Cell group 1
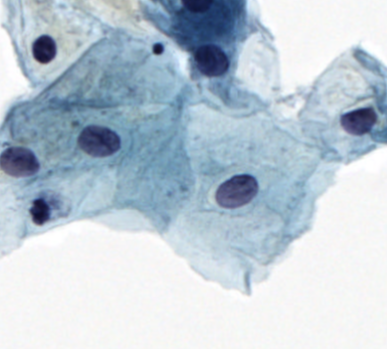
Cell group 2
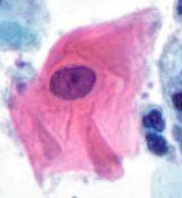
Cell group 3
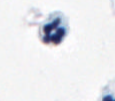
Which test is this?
Cervical cytology, Papanicolaou stain.
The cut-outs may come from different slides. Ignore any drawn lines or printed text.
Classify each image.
Cell group 1: intermediate squamous cell(s)
Cell group 2: LSIL
Cell group 3: neutrophil(s)